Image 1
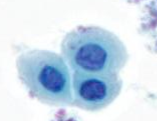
Pap test, light microscopy.
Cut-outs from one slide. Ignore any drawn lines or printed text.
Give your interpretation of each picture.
Squamous metaplasia. Category: non-neoplastic finding.
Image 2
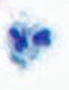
The finding here is neutrophil(s).
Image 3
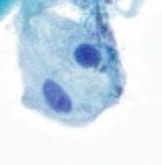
Seen here: intermediate squamous cell(s) (category: normal cellular component).
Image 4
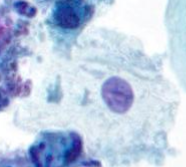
This shows intermediate squamous cell(s).
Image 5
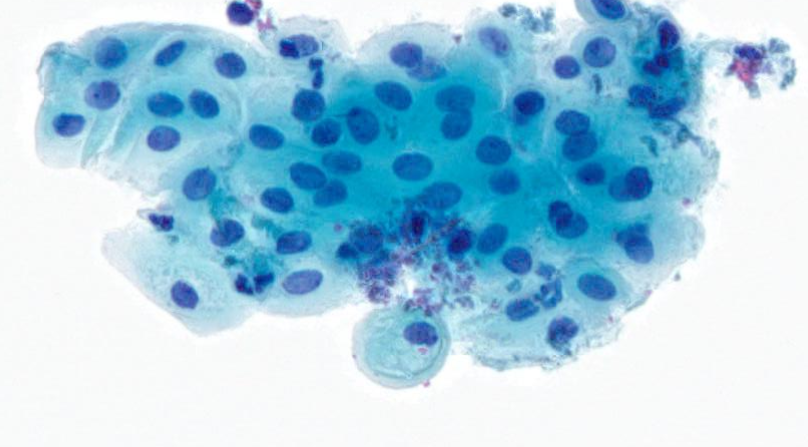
This shows squamous metaplasia.
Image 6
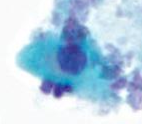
Interpretation: squamous metaplasia.
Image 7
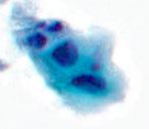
ASC-H.
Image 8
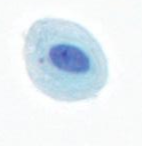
Parabasal cell(s).